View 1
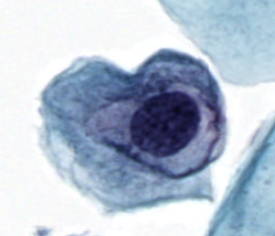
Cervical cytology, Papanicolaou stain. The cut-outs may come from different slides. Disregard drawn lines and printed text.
Finding: low-grade squamous intraepithelial lesion (LSIL)
Category: epithelial cell abnormality, squamous
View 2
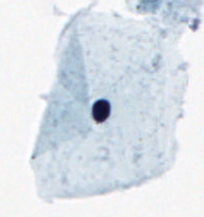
Finding: superficial squamous cell(s)
Category: normal cellular component
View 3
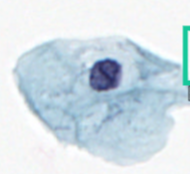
Finding: intermediate squamous cell(s)
Category: normal cellular component